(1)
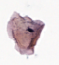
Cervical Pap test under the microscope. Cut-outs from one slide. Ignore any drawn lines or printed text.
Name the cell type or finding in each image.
Superficial squamous cell(s).
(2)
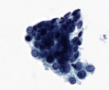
Seen here: HSIL (category: epithelial cell abnormality, squamous).
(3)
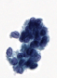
Seen here: HSIL (category: epithelial cell abnormality, squamous).
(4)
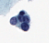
The finding here is HSIL.
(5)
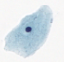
Seen here: superficial squamous cell(s) (category: normal cellular component).
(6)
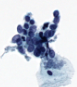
Seen here: HSIL (category: epithelial cell abnormality, squamous).